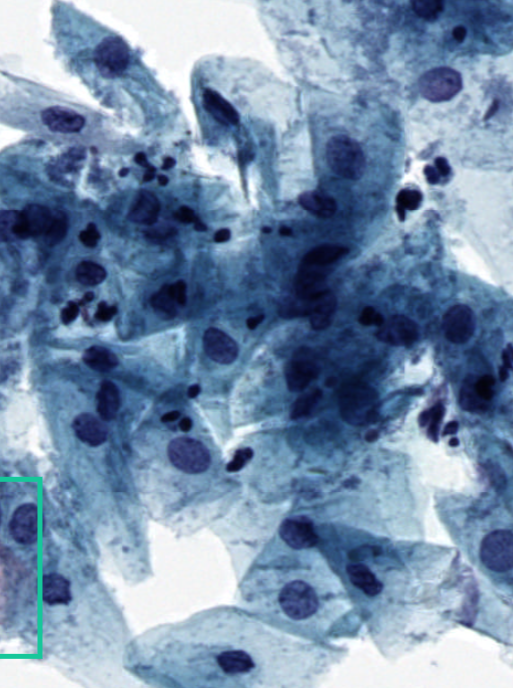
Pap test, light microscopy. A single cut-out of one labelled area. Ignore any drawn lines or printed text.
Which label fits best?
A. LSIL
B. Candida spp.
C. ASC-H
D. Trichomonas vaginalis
B. Candida spp.